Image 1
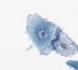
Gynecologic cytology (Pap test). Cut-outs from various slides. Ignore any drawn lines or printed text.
Squamous cell(s) with a perinuclear halo.
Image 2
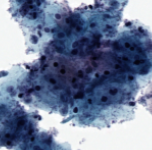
The finding here is shift in flora suggestive of bacterial vaginosis.
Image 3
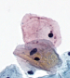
Seen here: superficial squamous cell(s) (category: normal cellular component).